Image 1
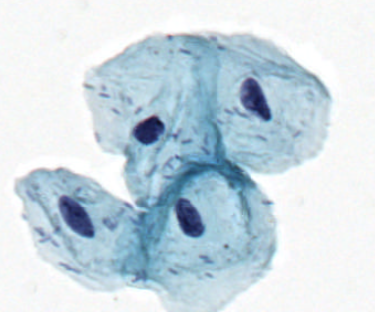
Cervical cytology, Papanicolaou stain.
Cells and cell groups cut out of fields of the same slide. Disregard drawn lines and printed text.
Read as intermediate squamous cell(s).
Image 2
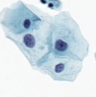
This shows ASC-US.
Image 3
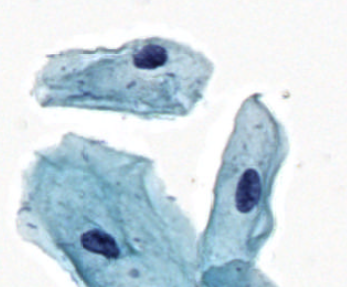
Intermediate squamous cell(s).
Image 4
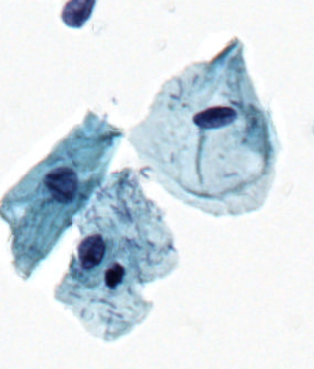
Interpretation: intermediate squamous cell(s).
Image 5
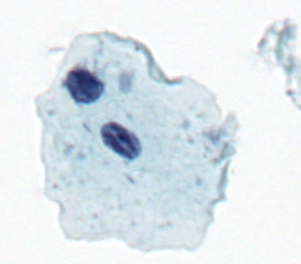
Read as intermediate squamous cell(s).